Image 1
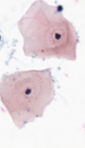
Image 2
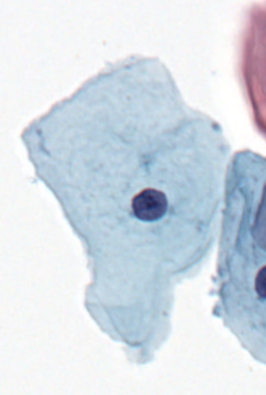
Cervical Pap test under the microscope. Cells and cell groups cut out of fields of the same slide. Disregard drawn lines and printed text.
Image 1: superficial squamous cell(s)
Image 2: intermediate squamous cell(s)